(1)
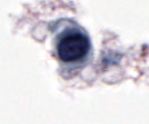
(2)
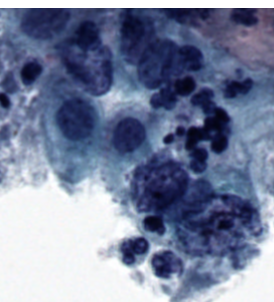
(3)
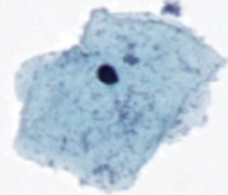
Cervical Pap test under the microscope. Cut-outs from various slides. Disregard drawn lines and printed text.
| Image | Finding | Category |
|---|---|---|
| 1 | atypical squamous cells, cannot exclude HSIL (ASC-H) | epithelial cell abnormality, squamous |
| 2 | high-grade squamous intraepithelial lesion (HSIL) | epithelial cell abnormality, squamous |
| 3 | superficial squamous cell(s) | normal cellular component |